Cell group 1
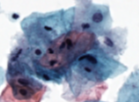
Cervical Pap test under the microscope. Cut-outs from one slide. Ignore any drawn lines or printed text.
Finding: Gardnerella vaginalis (shift in flora suggestive of bacterial vaginosis)
Category: organism
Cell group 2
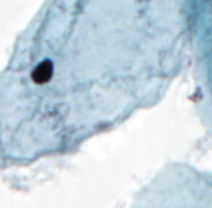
Finding: superficial squamous cell(s)
Category: normal cellular component